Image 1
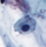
Cervical cytology, Papanicolaou stain.
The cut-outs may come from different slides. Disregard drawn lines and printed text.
{"finding": "parabasal cell(s)", "category": "normal cellular component"}
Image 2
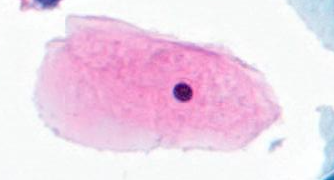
{"finding": "superficial squamous cell(s)", "category": "normal cellular component"}
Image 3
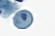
{"finding": "parabasal cell(s)", "category": "normal cellular component"}
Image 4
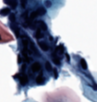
{"finding": "endocervical cell(s)", "category": "normal cellular component"}